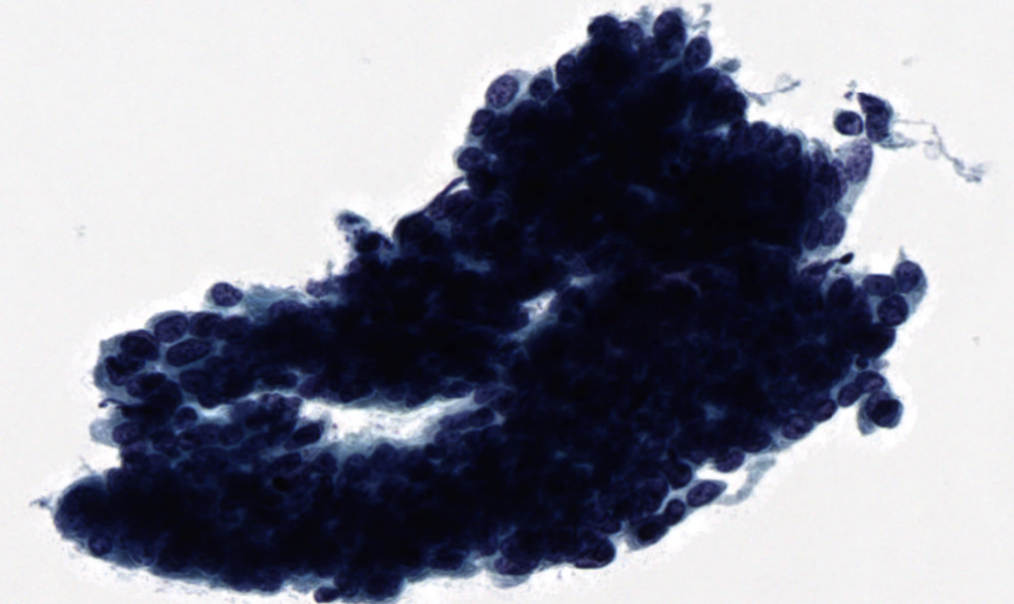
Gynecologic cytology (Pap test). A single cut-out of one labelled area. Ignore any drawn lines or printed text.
Seen here: endocervical glandular cell(s) (category: normal cellular component).